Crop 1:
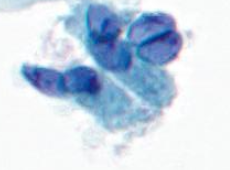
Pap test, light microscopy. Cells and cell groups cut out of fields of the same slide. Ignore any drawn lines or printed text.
Interpretation: endocervical glandular cell(s).
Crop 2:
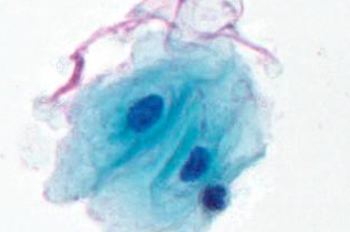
The finding here is intermediate squamous cell(s).